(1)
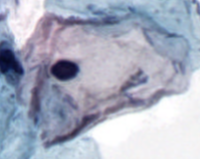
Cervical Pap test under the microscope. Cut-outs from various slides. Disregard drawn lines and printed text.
Superficial squamous cell(s).
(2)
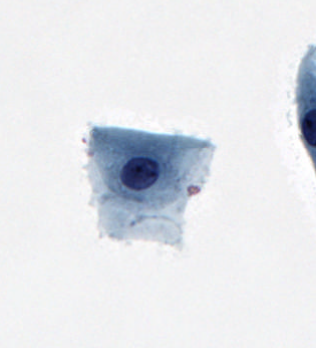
Interpretation: intermediate squamous cell(s).
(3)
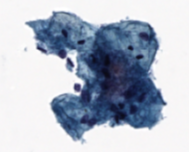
The finding here is Gardnerella vaginalis (shift in flora suggestive of bacterial vaginosis).
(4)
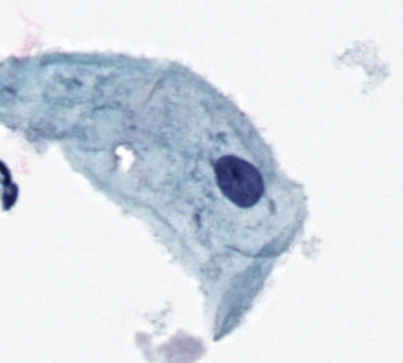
Intermediate squamous cell(s).
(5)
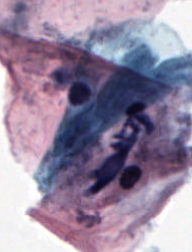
Superficial squamous cell(s). Category: normal cellular component.